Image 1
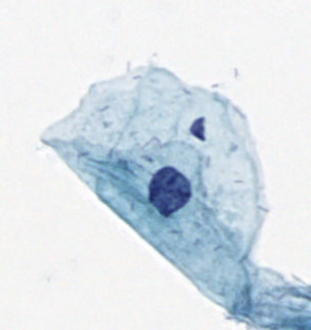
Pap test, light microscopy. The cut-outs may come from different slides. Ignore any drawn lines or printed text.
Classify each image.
Interpretation: intermediate squamous cell(s).
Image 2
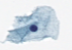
Interpretation: shift in flora suggestive of bacterial vaginosis.
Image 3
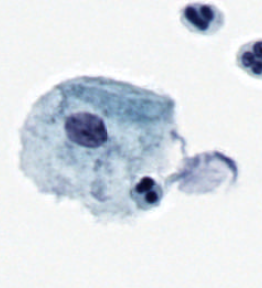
Seen here: intermediate squamous cell(s) (category: normal cellular component).
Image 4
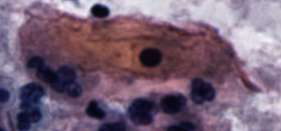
Superficial squamous cell(s). Category: normal cellular component.